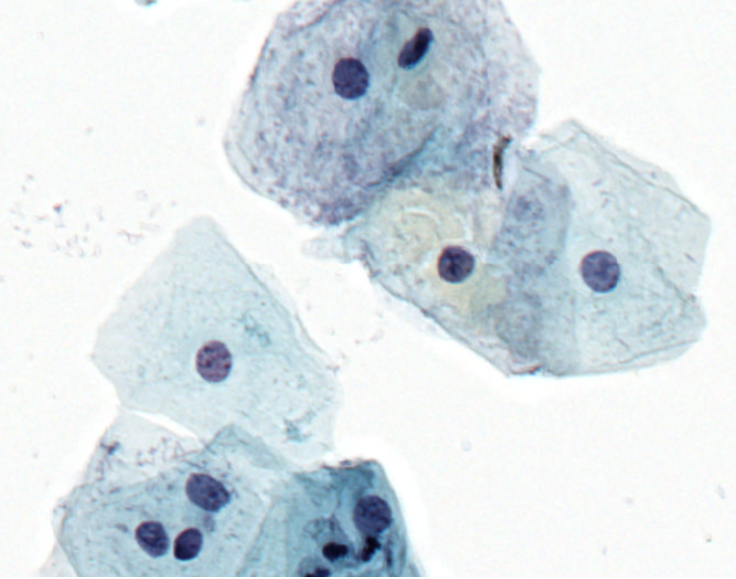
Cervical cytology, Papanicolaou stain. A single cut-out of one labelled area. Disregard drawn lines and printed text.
Read as intermediate squamous cell(s).